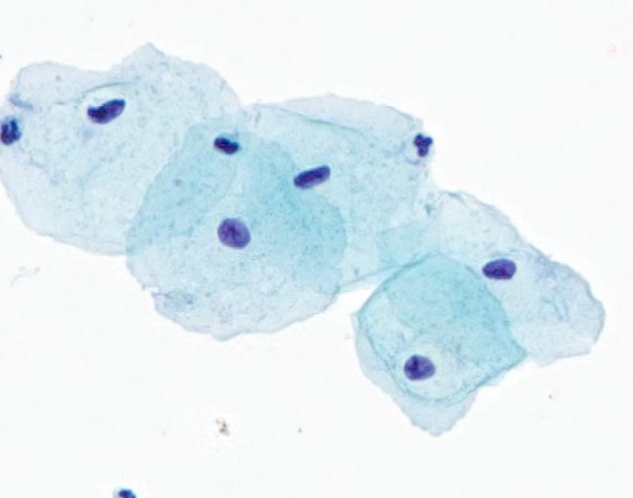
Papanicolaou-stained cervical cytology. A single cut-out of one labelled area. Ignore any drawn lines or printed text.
This shows intermediate squamous cell(s).